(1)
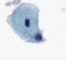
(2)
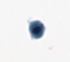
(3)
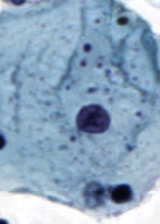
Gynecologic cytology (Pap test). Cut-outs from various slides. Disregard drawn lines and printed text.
Image 1: intermediate squamous cell(s)
Image 2: basal cell(s)
Image 3: intermediate squamous cell(s)